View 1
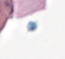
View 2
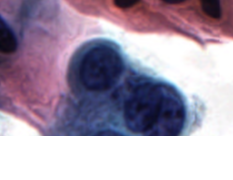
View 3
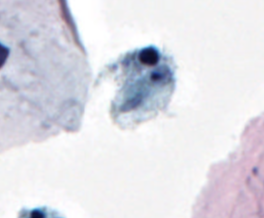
Papanicolaou-stained cervical cytology.
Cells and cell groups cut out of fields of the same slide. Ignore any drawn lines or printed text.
View 1: Trichomonas vaginalis
View 2: squamous metaplasia
View 3: Trichomonas vaginalis